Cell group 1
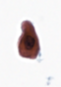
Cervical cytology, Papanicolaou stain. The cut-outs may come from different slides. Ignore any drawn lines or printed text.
Seen here: low-grade squamous intraepithelial lesion (LSIL) (category: epithelial cell abnormality, squamous).
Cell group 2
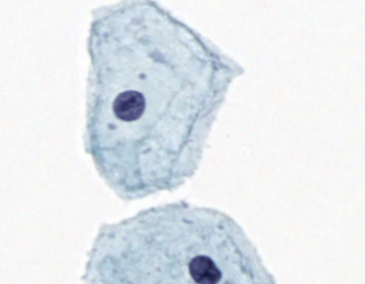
Interpretation: intermediate squamous cell(s).